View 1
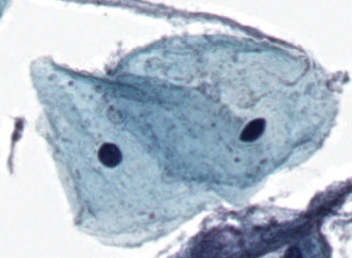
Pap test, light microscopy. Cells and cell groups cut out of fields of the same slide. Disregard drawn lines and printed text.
{"finding": "superficial squamous cell(s)", "category": "normal cellular component"}
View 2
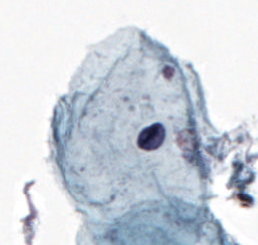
{"finding": "superficial squamous cell(s)", "category": "normal cellular component"}